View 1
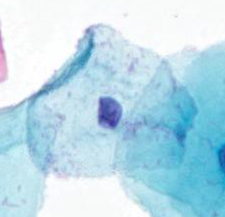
Cervical cytology, Papanicolaou stain.
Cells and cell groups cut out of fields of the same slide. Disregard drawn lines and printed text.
Read as intermediate squamous cell(s).
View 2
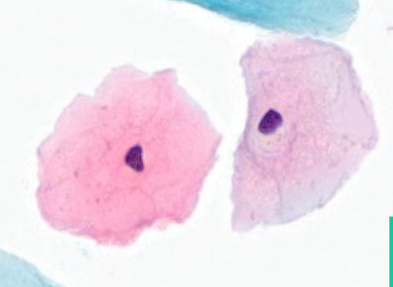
Read as superficial squamous cell(s).
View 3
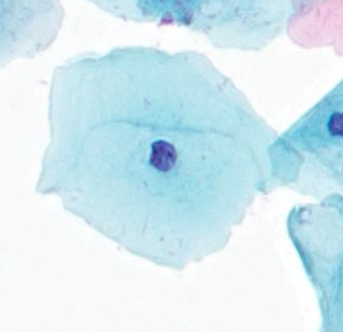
This shows intermediate squamous cell(s).
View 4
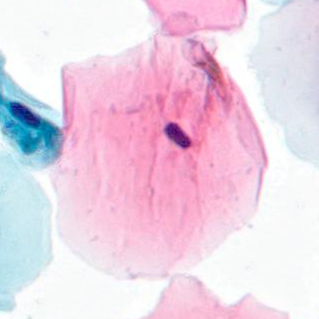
Seen here: superficial squamous cell(s) (category: normal cellular component).
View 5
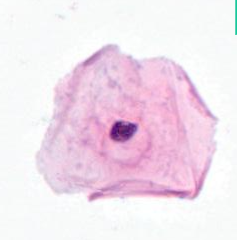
Interpretation: superficial squamous cell(s).